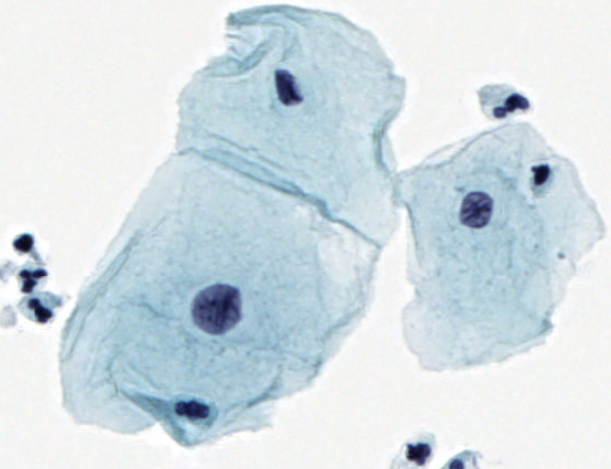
Papanicolaou-stained cervical cytology.
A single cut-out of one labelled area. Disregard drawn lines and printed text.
The finding here is intermediate squamous cell(s).